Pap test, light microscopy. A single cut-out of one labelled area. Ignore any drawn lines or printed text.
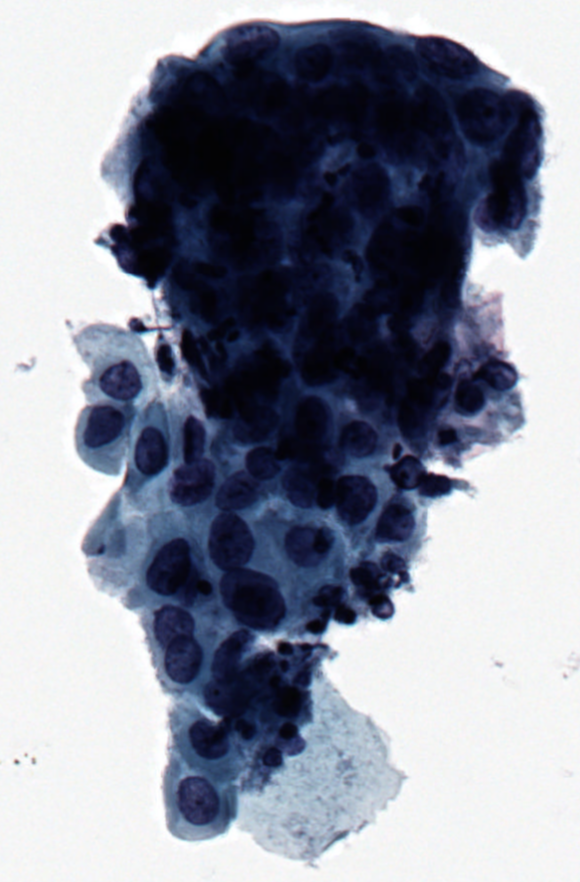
Finding: endocervical glandular cell(s)
Category: normal cellular component